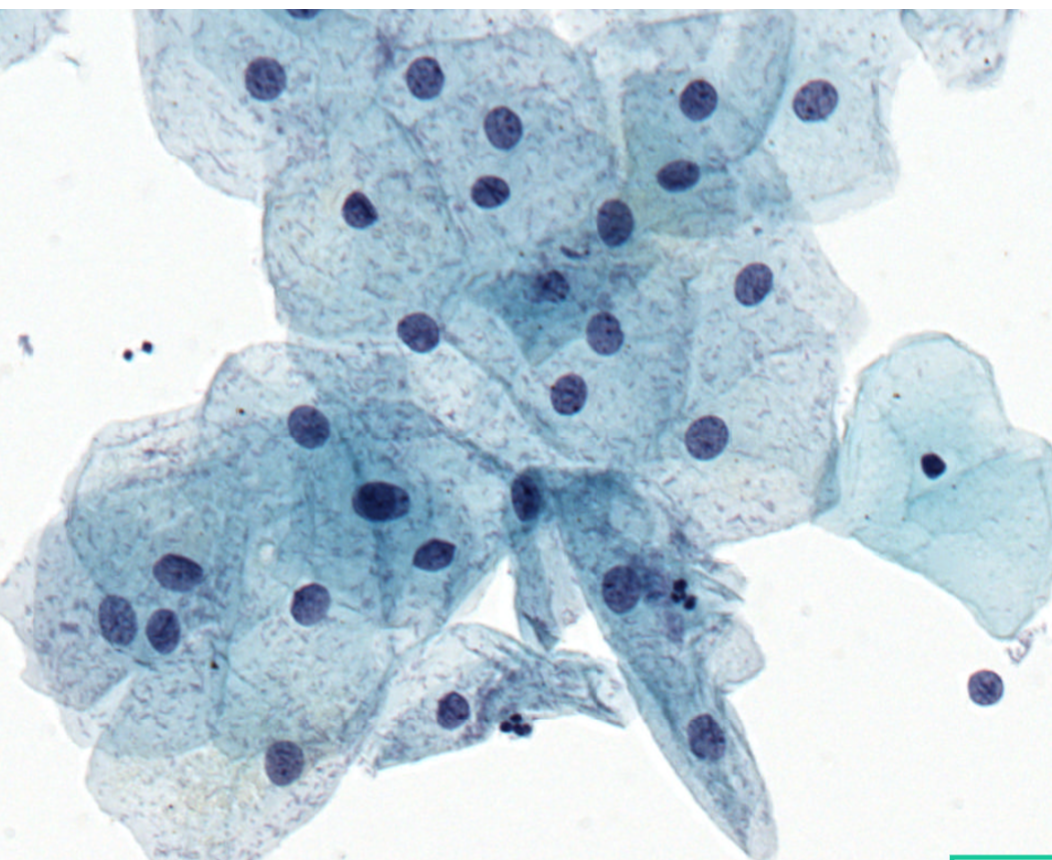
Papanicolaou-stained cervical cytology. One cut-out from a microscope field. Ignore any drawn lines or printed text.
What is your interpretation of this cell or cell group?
Read as intermediate squamous cell(s).